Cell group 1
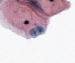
Cervical Pap test under the microscope.
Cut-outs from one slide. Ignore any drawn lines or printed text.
Trichomonas vaginalis. Category: organism.
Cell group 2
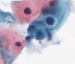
Trichomonas vaginalis.
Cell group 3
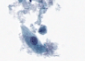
Trichomonas vaginalis.
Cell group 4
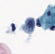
Seen here: Trichomonas vaginalis (category: organism).